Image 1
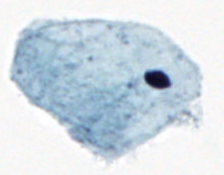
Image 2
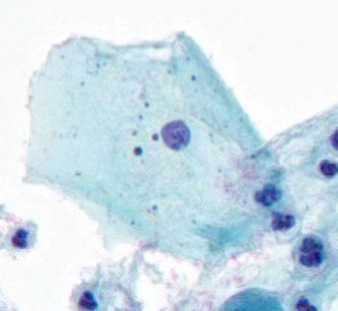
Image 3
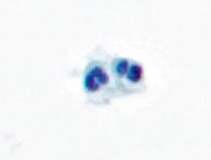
Cervical cytology, Papanicolaou stain.
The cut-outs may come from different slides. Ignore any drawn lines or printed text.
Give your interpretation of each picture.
Image 1: superficial squamous cell(s)
Image 2: intermediate squamous cell(s)
Image 3: polymorphonuclear neutrophil(s)